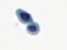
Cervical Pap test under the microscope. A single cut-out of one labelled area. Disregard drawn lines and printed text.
High-grade squamous intraepithelial lesion (HSIL).